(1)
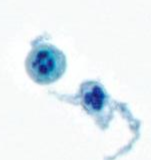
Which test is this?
Cervical cytology, Papanicolaou stain.
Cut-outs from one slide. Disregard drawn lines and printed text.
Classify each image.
Read as polymorphonuclear neutrophil(s).
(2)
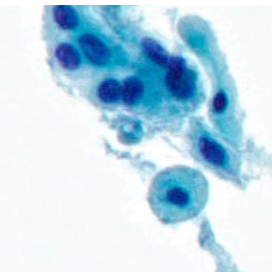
This shows parabasal cell(s).
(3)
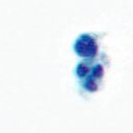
Interpretation: polymorphonuclear neutrophil(s).
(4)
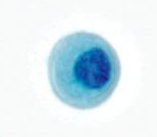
Seen here: parabasal cell(s) (category: normal cellular component).
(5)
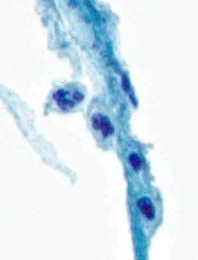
The finding here is polymorphonuclear neutrophil(s).
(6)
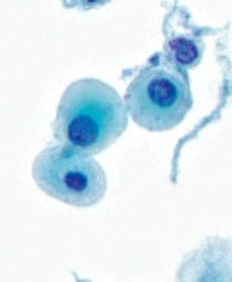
The finding here is parabasal cell(s).
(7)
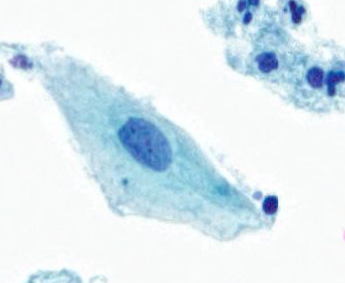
Seen here: squamous cell(s) with repair (category: non-neoplastic finding).
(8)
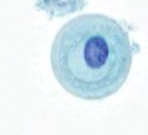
Parabasal cell(s). Category: normal cellular component.